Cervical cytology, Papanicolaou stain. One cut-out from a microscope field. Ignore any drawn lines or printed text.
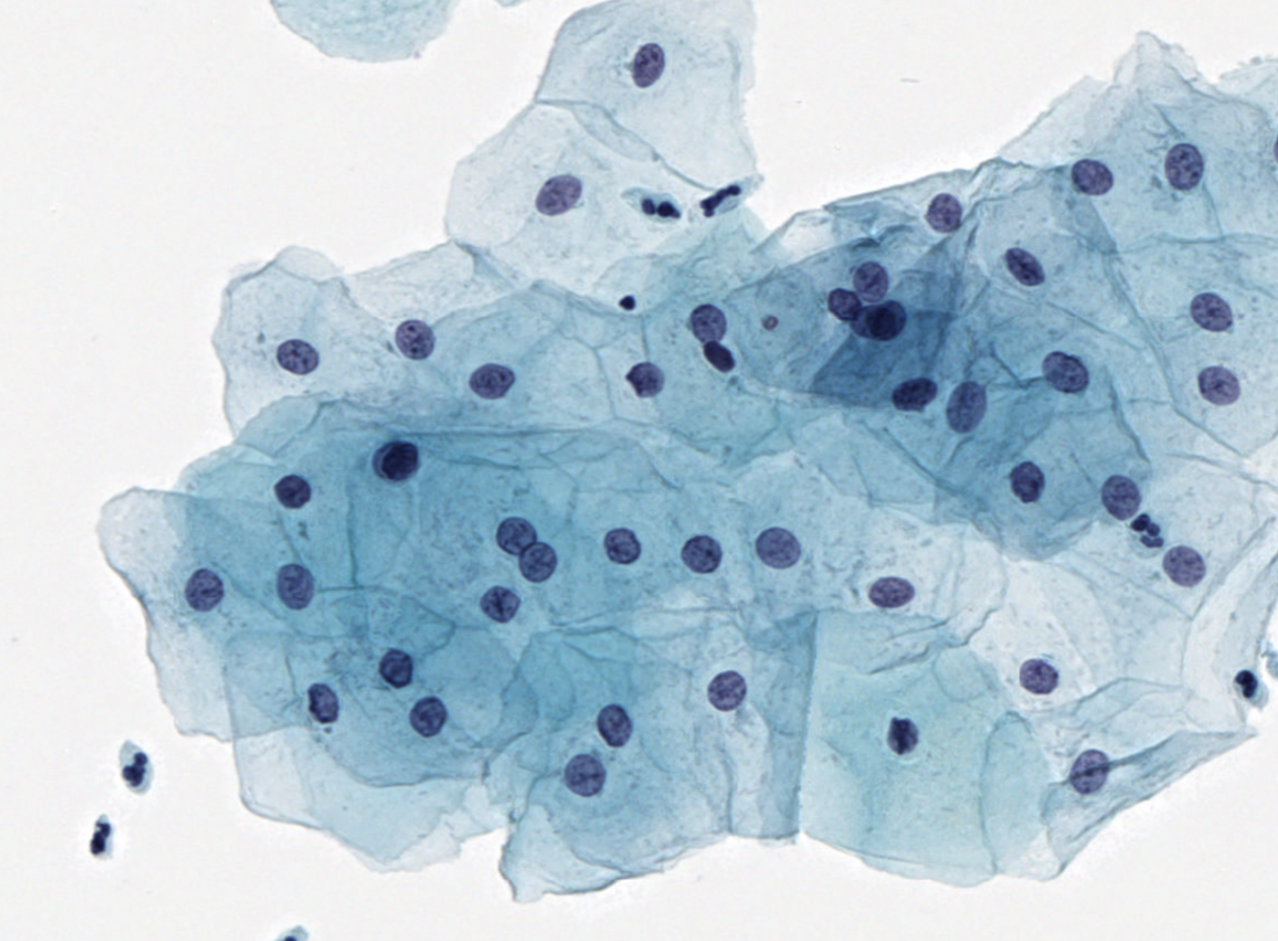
Finding: intermediate squamous cell(s)
Category: normal cellular component